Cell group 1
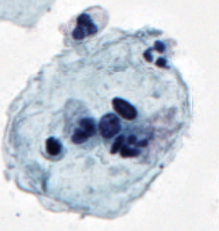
Cervical cytology, Papanicolaou stain.
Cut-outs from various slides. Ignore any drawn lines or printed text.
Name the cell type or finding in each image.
Seen here: intermediate squamous cell(s) (category: normal cellular component).
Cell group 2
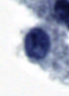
This shows lymphocyte(s).